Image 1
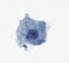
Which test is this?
Cervical cytology, Papanicolaou stain.
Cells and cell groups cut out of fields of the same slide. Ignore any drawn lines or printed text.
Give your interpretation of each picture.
Squamous metaplasia.
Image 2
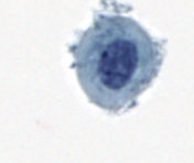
Interpretation: squamous metaplasia.
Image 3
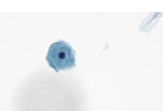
Squamous metaplasia.
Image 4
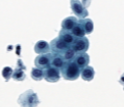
Squamous metaplasia. Category: non-neoplastic finding.